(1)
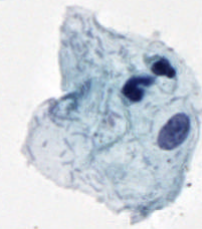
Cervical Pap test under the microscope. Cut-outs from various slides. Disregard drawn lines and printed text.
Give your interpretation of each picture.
This shows intermediate squamous cell(s).
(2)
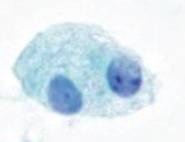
Squamous metaplasia. Category: non-neoplastic finding.
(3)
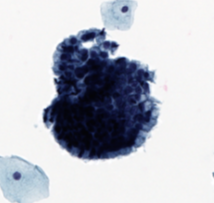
Interpretation: ASC-H.
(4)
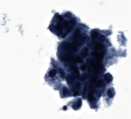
Read as atypical glandular cells, not otherwise specified (AGC-NOS).
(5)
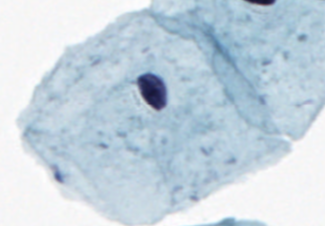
Intermediate squamous cell(s). Category: normal cellular component.